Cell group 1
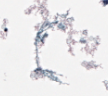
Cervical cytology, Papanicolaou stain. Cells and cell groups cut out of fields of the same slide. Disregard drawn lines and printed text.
{"finding": "Candida spp.", "category": "organism"}
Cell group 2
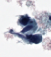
{"finding": "adenocarcinoma, NOS", "category": "epithelial cell abnormality, glandular"}
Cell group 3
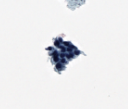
{"finding": "atypical glandular cells, NOS", "category": "epithelial cell abnormality, glandular"}
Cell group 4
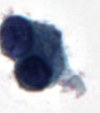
{"finding": "atypical glandular cells, NOS", "category": "epithelial cell abnormality, glandular"}